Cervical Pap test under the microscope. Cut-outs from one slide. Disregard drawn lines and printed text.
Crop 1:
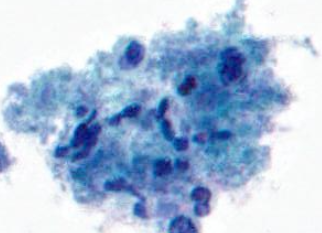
Interpretation: Gardnerella vaginalis (shift in flora suggestive of bacterial vaginosis).
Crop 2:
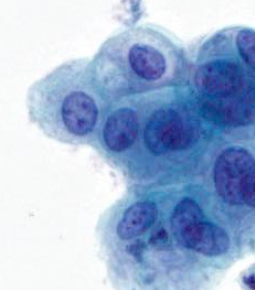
The finding here is ASC-H.
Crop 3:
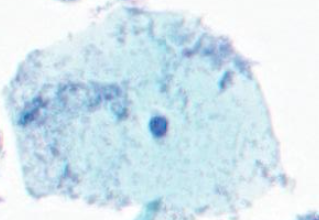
Interpretation: Gardnerella vaginalis (shift in flora suggestive of bacterial vaginosis).
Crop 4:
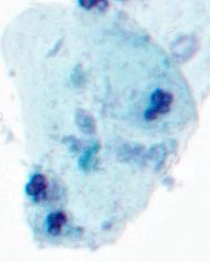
Superficial squamous cell(s).
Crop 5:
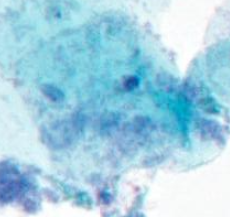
Read as Gardnerella vaginalis (shift in flora suggestive of bacterial vaginosis).